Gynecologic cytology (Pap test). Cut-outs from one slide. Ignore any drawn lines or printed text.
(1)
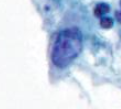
Histiocyte(s).
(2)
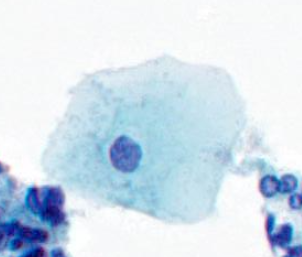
The finding here is intermediate squamous cell(s).
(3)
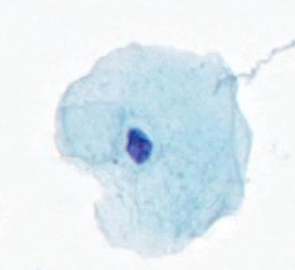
The finding here is intermediate squamous cell(s).
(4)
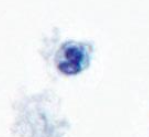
Read as neutrophil(s).